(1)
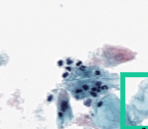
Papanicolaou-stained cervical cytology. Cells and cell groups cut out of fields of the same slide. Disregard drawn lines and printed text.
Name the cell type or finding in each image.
Read as neutrophil(s).
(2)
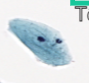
Superficial squamous cell(s).
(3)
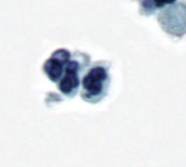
This shows neutrophil(s).
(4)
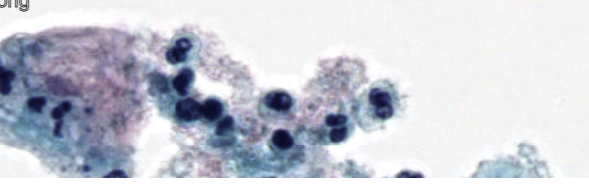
Read as neutrophil(s).
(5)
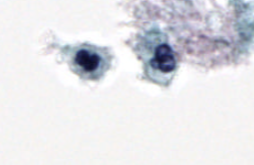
This shows neutrophil(s).
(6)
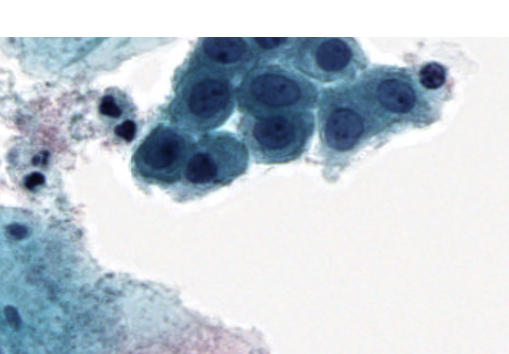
This shows squamous metaplasia.